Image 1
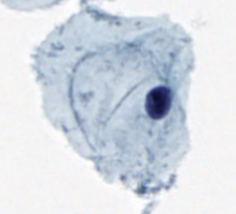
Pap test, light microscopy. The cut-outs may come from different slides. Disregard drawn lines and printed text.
{"finding": "superficial squamous cell(s)", "category": "normal cellular component"}
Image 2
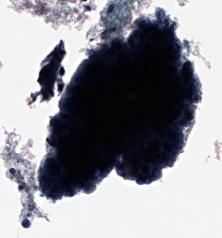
{"finding": "HSIL", "category": "epithelial cell abnormality, squamous"}